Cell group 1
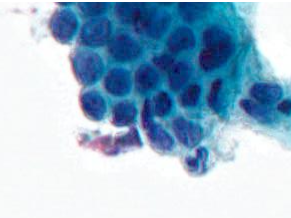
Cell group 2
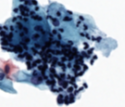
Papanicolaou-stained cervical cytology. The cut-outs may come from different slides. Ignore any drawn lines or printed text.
Cell group 1: endocervical cell(s)
Cell group 2: polymorphonuclear neutrophil(s)